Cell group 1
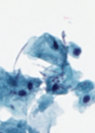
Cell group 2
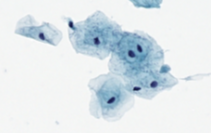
Cervical cytology, Papanicolaou stain.
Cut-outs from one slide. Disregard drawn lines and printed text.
Cell group 1: Candida spp.
Cell group 2: superficial squamous cell(s)